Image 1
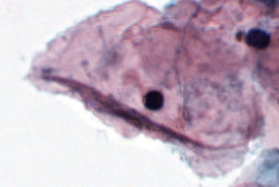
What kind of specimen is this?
Cervical Pap test under the microscope.
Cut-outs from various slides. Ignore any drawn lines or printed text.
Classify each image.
Interpretation: superficial squamous cell(s).
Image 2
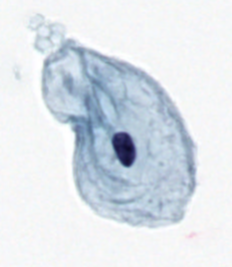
Seen here: intermediate squamous cell(s) (category: normal cellular component).
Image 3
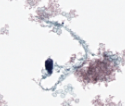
Fungal organisms morphologically consistent with Candida spp. Category: organism.
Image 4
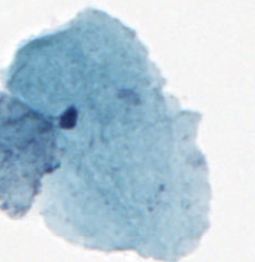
Read as superficial squamous cell(s).
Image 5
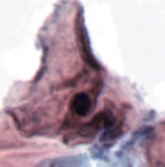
Superficial squamous cell(s). Category: normal cellular component.